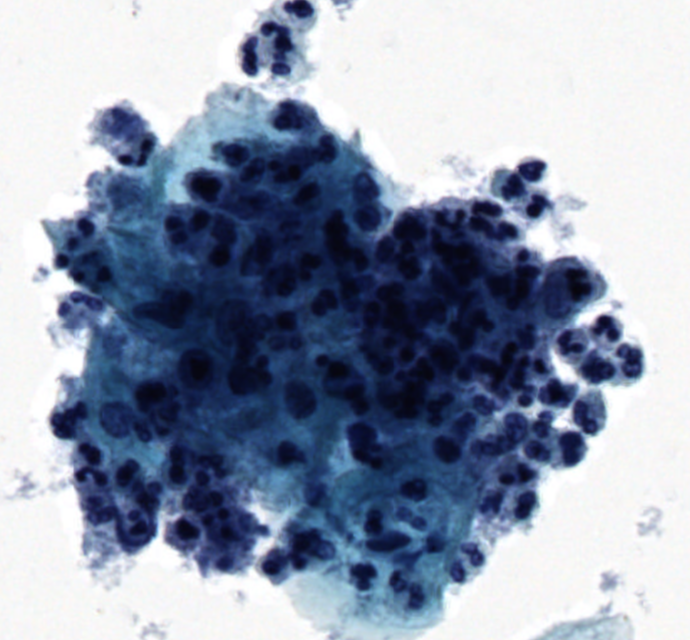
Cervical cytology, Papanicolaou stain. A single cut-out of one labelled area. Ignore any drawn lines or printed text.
Finding: neutrophil(s)